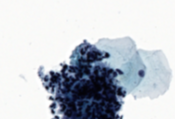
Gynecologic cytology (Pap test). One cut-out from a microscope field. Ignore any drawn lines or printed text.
The finding here is neutrophil(s).